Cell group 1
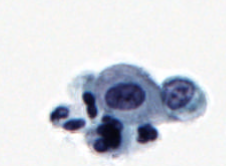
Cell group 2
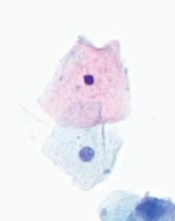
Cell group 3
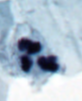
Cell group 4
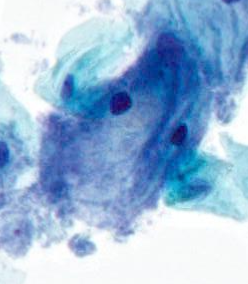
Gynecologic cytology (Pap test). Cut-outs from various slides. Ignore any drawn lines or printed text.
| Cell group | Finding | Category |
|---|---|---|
| 1 | ASC-H | epithelial cell abnormality, squamous |
| 2 | superficial squamous cell(s) | normal cellular component |
| 3 | neutrophil(s) | - |
| 4 | shift in flora suggestive of bacterial vaginosis | organism |